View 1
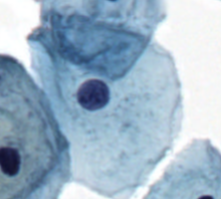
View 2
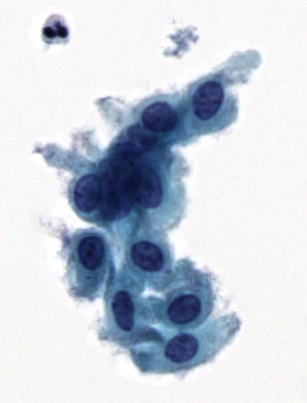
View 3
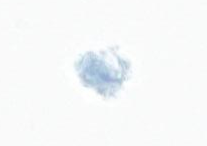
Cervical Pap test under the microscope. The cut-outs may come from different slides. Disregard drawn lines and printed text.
View 1: intermediate squamous cell(s)
View 2: parabasal cell(s)
View 3: Trichomonas vaginalis